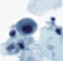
Cervical Pap test under the microscope.
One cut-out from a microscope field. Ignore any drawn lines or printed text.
Seen here: low-grade squamous intraepithelial lesion (LSIL) (category: epithelial cell abnormality, squamous).